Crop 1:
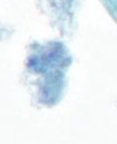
Cervical Pap test under the microscope.
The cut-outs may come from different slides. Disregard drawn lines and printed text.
Finding: Trichomonas vaginalis
Category: organism
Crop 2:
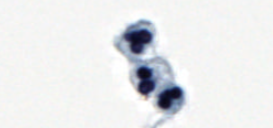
Finding: neutrophil(s)
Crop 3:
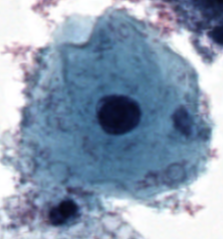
Finding: intermediate squamous cell(s)
Category: normal cellular component
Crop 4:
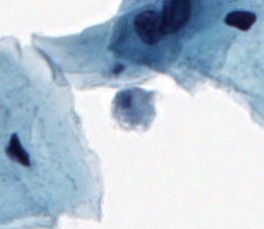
Finding: Trichomonas vaginalis
Category: organism